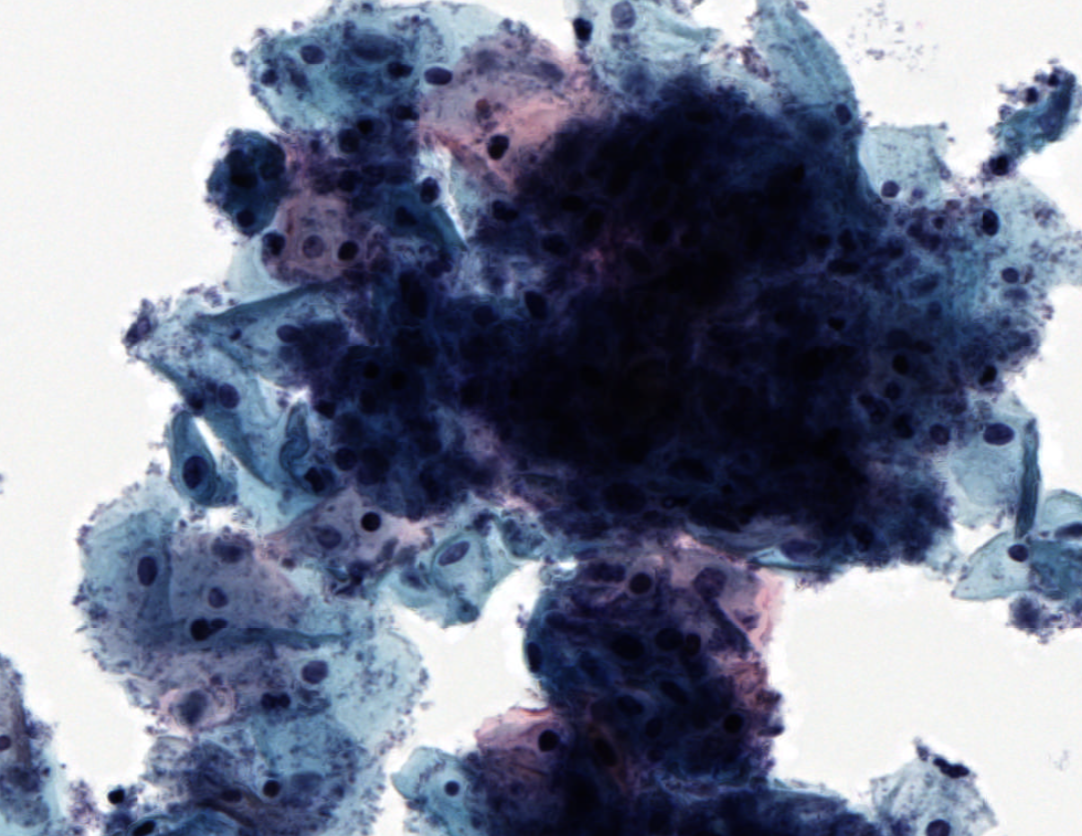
Gynecologic cytology (Pap test).
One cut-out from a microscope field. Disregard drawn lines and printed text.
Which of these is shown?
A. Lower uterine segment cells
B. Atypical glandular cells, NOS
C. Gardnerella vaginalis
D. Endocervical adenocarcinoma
C. Gardnerella vaginalis